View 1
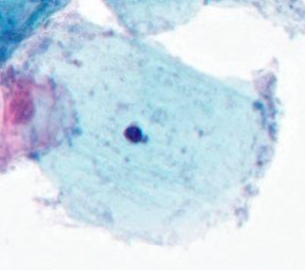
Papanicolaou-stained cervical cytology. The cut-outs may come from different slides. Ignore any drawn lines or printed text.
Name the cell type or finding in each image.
This shows superficial squamous cell(s).
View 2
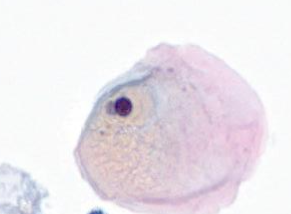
The finding here is superficial squamous cell(s).
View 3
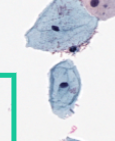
Intermediate squamous cell(s).
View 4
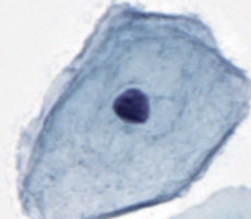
This shows intermediate squamous cell(s).
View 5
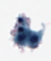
Seen here: squamous metaplasia (category: non-neoplastic finding).